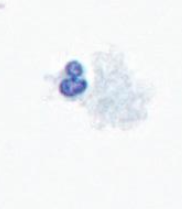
Cervical cytology, Papanicolaou stain.
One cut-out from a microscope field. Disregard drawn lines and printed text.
Read as neutrophil(s).